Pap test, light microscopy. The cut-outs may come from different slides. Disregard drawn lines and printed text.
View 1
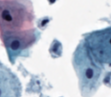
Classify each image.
The finding here is Trichomonas vaginalis.
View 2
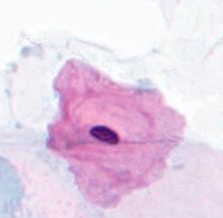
Seen here: superficial squamous cell(s) (category: normal cellular component).